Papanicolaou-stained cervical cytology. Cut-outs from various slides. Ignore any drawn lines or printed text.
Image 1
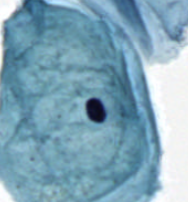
{"finding": "superficial squamous cell(s)", "category": "normal cellular component"}
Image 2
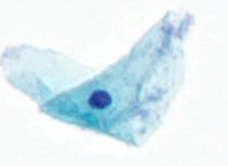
{"finding": "intermediate squamous cell(s)", "category": "normal cellular component"}